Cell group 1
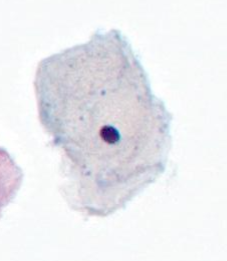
Cervical cytology, Papanicolaou stain.
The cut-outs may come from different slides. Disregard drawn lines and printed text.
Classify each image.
Superficial squamous cell(s). Category: normal cellular component.
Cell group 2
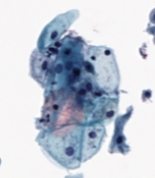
Interpretation: intermediate squamous cell(s).
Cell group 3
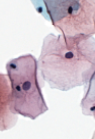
Read as superficial squamous cell(s).
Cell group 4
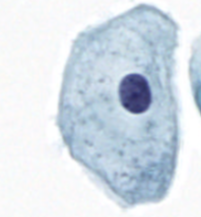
This shows intermediate squamous cell(s).
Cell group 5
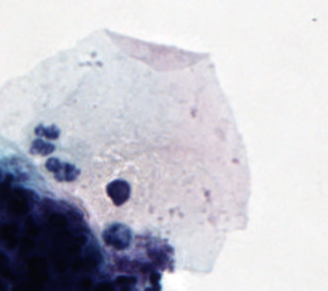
Read as superficial squamous cell(s).